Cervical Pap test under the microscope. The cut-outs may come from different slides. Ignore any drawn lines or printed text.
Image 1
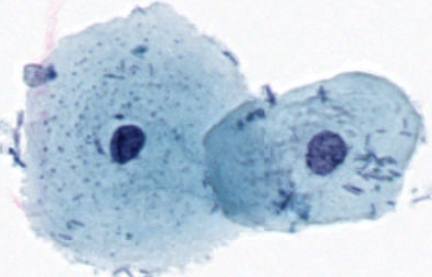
Finding: intermediate squamous cell(s)
Category: normal cellular component
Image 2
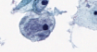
Finding: Gardnerella vaginalis (shift in flora suggestive of bacterial vaginosis)
Category: organism
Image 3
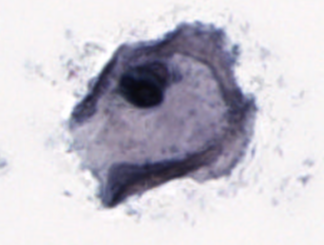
Finding: superficial squamous cell(s)
Category: normal cellular component
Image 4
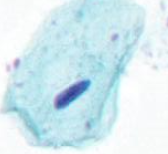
Finding: superficial squamous cell(s)
Category: normal cellular component
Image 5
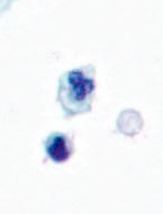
Finding: neutrophil(s)